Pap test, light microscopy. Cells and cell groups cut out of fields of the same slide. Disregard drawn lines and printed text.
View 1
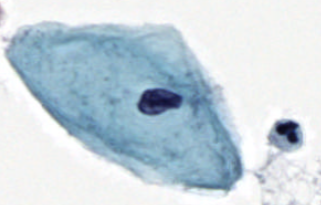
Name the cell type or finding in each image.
The finding here is intermediate squamous cell(s).
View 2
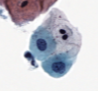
The finding here is squamous metaplasia.
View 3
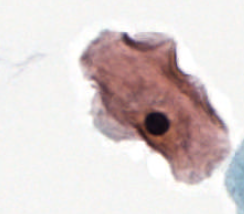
Superficial squamous cell(s).
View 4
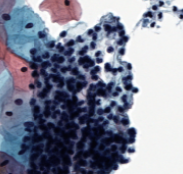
This shows neutrophil(s).
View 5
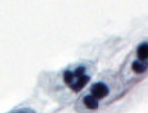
Read as neutrophil(s).